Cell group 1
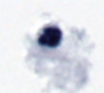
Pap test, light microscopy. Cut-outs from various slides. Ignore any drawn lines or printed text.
Read as polymorphonuclear neutrophil(s).
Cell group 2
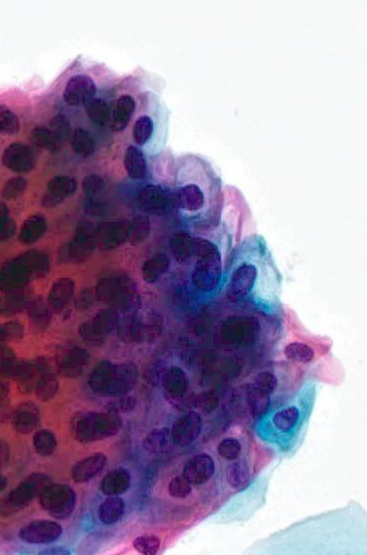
ASC-US.